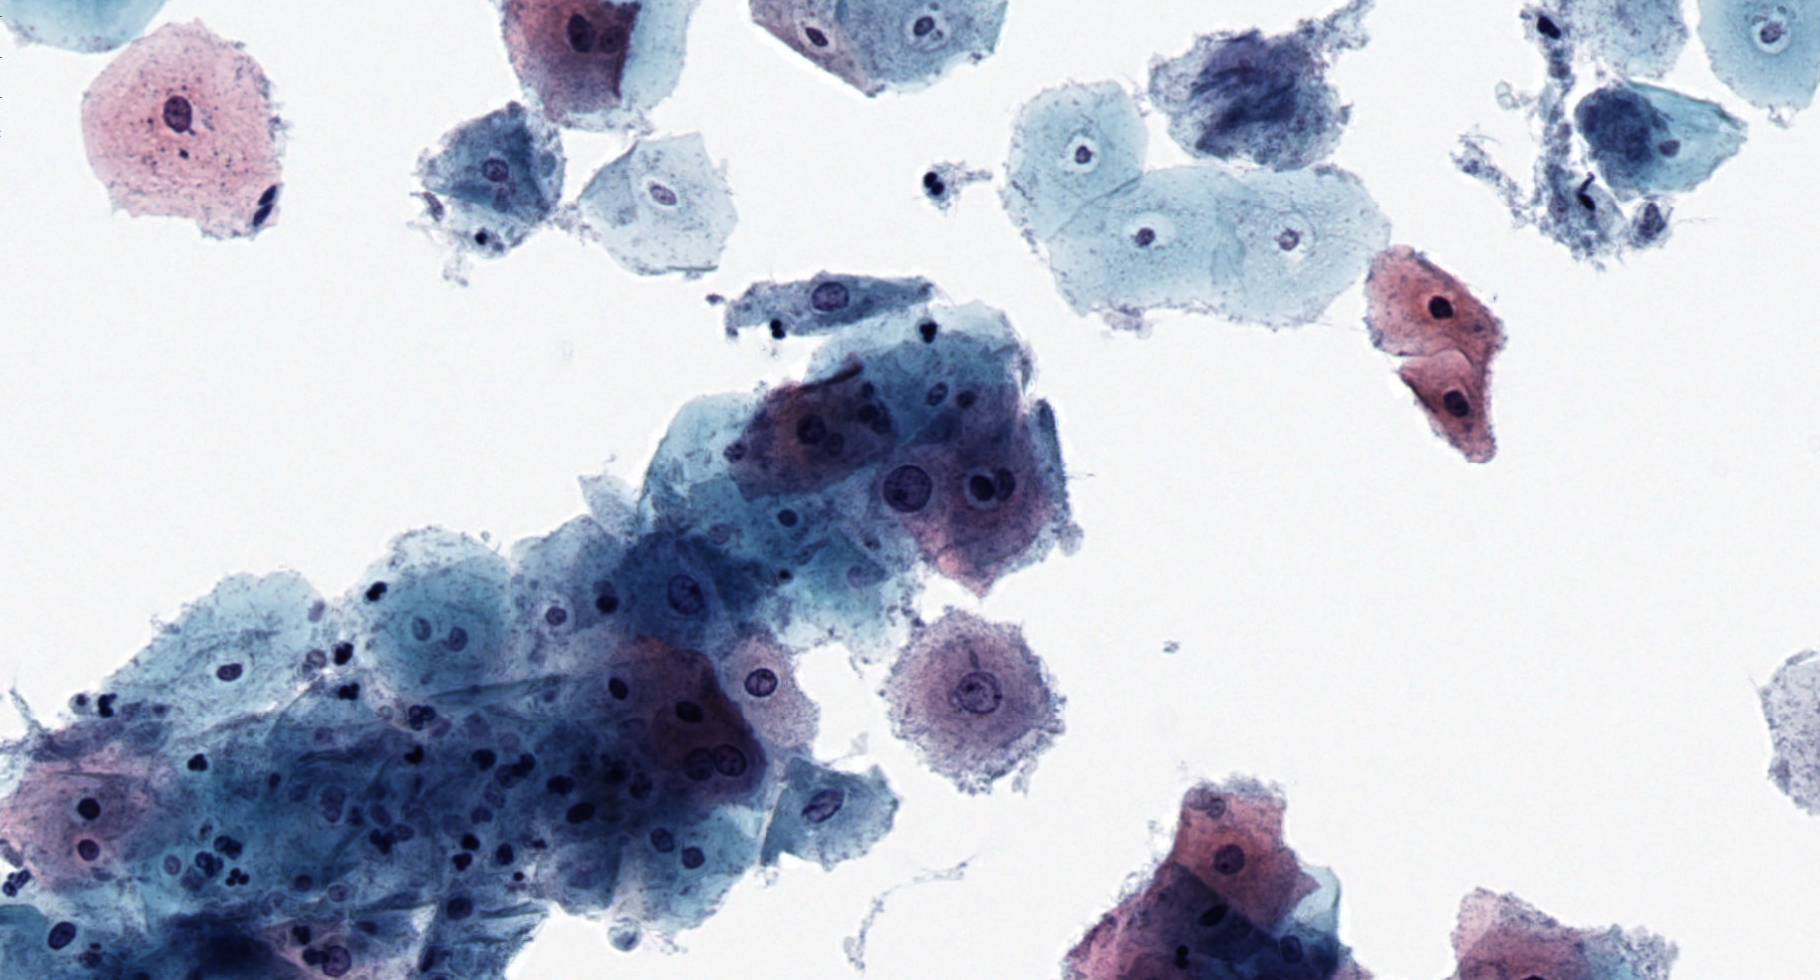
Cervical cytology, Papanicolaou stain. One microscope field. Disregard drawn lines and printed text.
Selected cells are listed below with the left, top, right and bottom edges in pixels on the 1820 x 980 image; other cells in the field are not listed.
Trichomonas vaginalis at left=271, top=568, right=368, bottom=651
Squamous cell(s) with a perinuclear halo at left=515, top=81, right=823, bottom=319
Trichomonas vaginalis at left=580, top=901, right=682, bottom=977
Squamous cell(s) with a perinuclear halo at left=973, top=40, right=1424, bottom=414